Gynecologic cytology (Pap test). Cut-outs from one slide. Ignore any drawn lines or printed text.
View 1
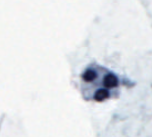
Read as neutrophil(s).
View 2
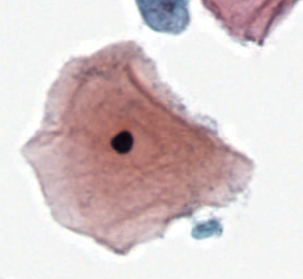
Superficial squamous cell(s).
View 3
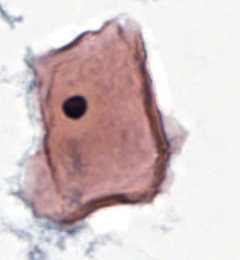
The finding here is superficial squamous cell(s).